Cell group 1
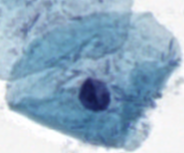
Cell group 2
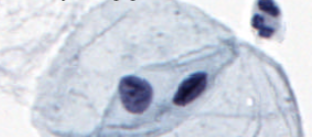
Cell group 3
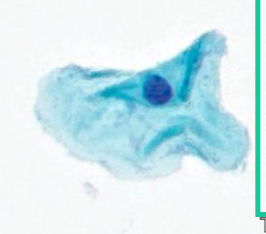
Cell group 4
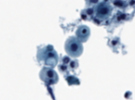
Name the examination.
Gynecologic cytology (Pap test).
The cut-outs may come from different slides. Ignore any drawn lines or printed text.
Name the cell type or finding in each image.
Cell group 1: intermediate squamous cell(s)
Cell group 2: intermediate squamous cell(s)
Cell group 3: intermediate squamous cell(s)
Cell group 4: squamous metaplasia